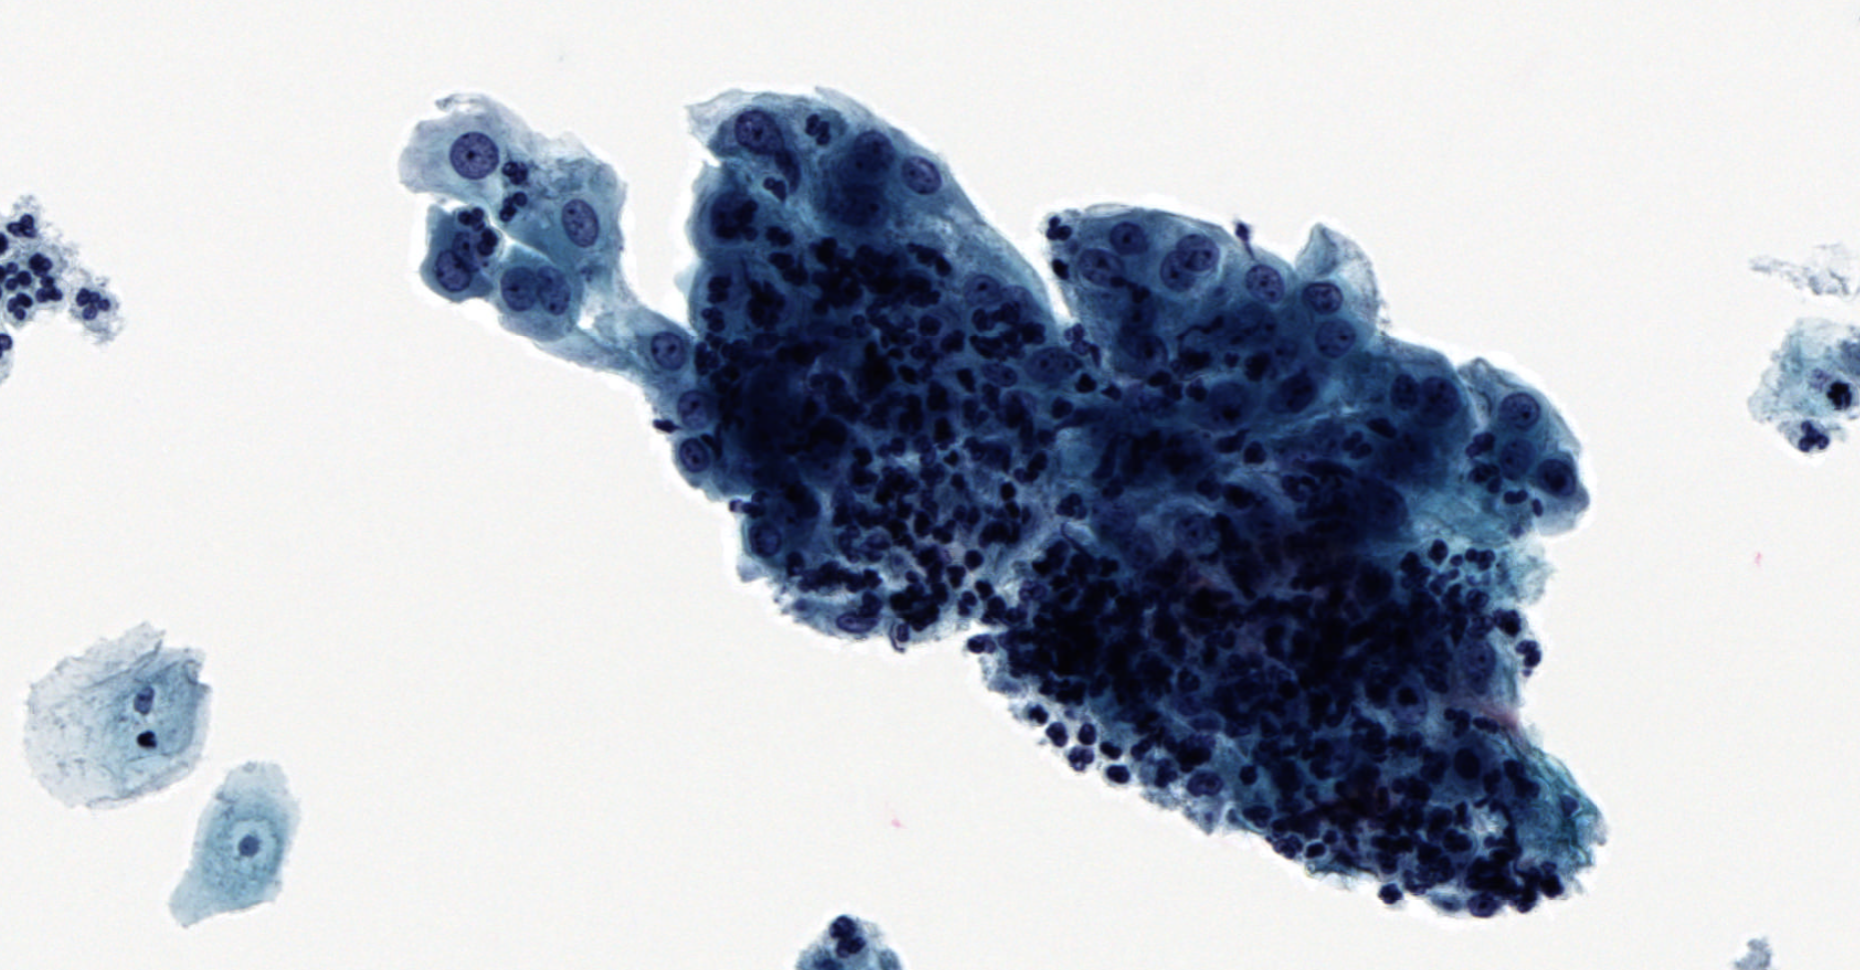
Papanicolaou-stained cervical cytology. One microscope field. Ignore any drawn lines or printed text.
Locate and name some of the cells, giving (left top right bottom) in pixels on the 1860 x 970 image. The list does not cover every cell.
Intermediate squamous cell(s) at (0 532 262 807)